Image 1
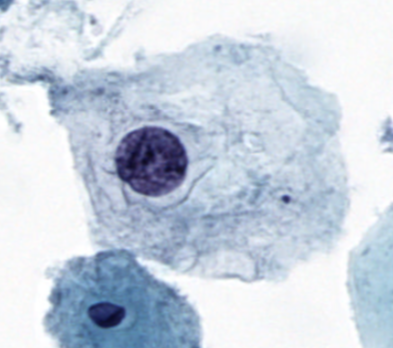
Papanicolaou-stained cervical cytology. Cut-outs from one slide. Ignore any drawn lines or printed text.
The finding here is LSIL.
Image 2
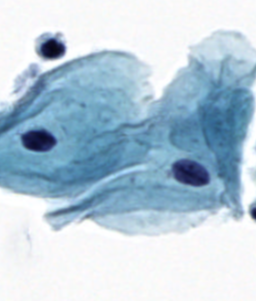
Read as superficial squamous cell(s).
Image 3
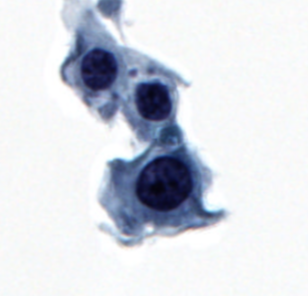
High-grade squamous intraepithelial lesion (HSIL). Category: epithelial cell abnormality, squamous.
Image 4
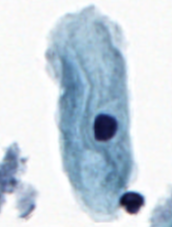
Superficial squamous cell(s).
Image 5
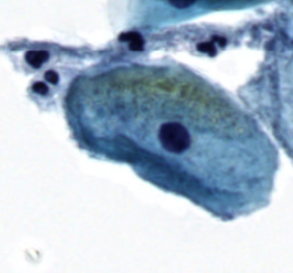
Interpretation: superficial squamous cell(s).
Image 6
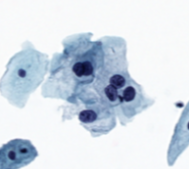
This shows LSIL.